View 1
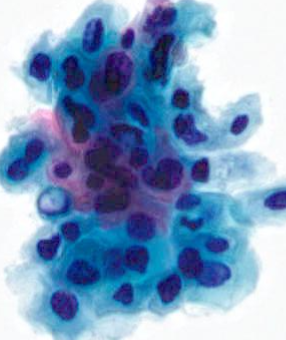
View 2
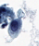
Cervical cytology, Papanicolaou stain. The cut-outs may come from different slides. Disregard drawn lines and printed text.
{"view_1": "LSIL", "view_2": "ASC-H"}